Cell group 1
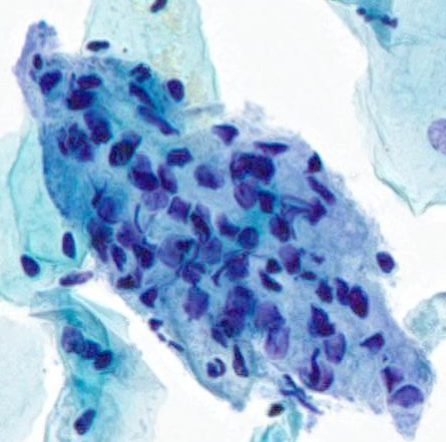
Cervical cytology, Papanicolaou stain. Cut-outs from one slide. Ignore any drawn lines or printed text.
Read as squamous metaplasia.
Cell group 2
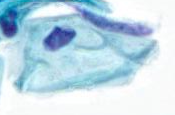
Intermediate squamous cell(s). Category: normal cellular component.
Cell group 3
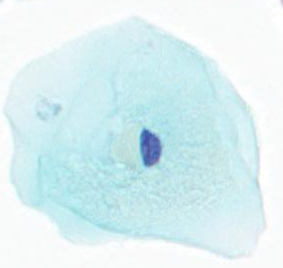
Seen here: intermediate squamous cell(s) (category: normal cellular component).